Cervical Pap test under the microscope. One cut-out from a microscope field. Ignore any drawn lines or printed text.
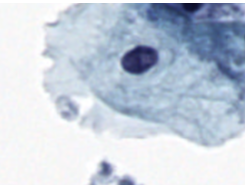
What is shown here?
Read as intermediate squamous cell(s).